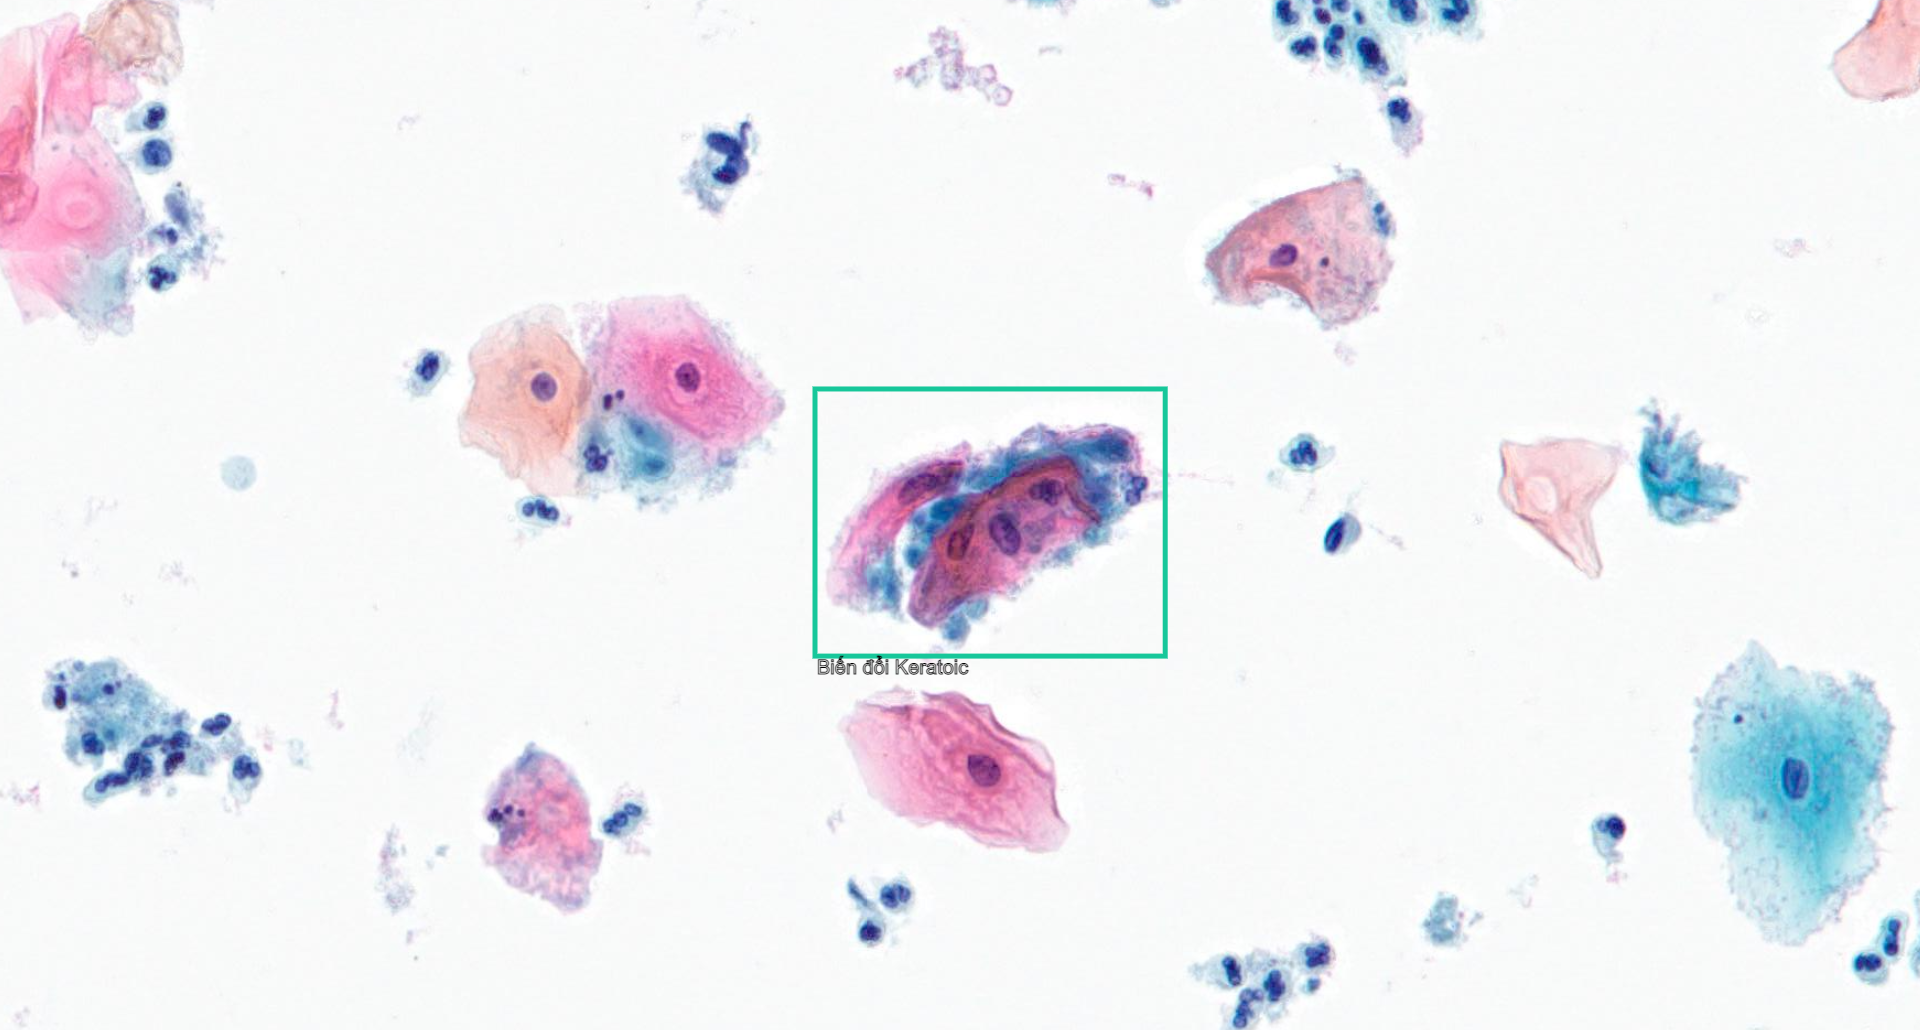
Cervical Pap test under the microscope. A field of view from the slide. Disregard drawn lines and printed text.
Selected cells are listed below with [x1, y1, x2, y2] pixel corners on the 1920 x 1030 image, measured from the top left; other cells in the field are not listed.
- [584, 399, 698, 506]: Trichomonas vaginalis
- [815, 389, 1165, 656]: Trichomonas vaginalis